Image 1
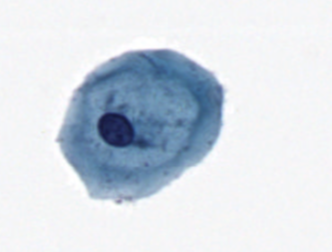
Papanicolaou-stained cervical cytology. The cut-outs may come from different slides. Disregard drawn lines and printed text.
{"finding": "squamous metaplasia", "category": "non-neoplastic finding"}
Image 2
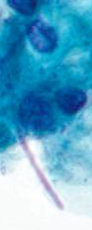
{"finding": "Candida spp.", "category": "organism"}
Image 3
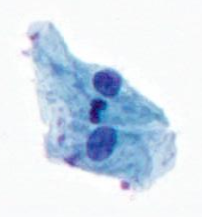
{"finding": "intermediate squamous cell(s)", "category": "normal cellular component"}
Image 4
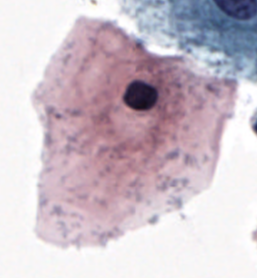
{"finding": "superficial squamous cell(s)", "category": "normal cellular component"}
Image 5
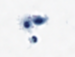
{"finding": "squamous metaplasia", "category": "non-neoplastic finding"}